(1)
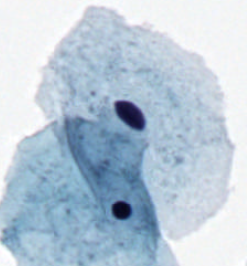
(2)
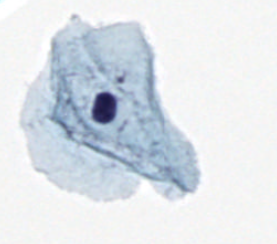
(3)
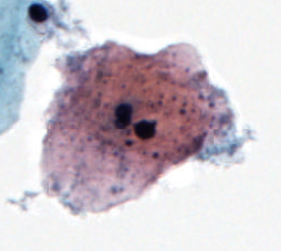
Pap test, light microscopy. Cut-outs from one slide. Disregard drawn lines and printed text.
Image 1: intermediate squamous cell(s)
Image 2: intermediate squamous cell(s)
Image 3: superficial squamous cell(s)